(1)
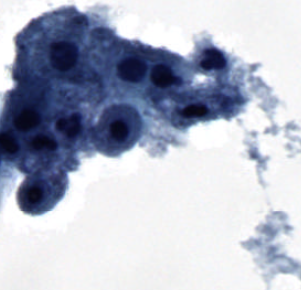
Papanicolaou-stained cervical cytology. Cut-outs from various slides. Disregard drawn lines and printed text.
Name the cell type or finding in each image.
The finding here is parabasal cell(s).
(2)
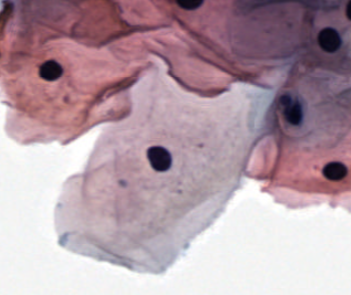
Interpretation: superficial squamous cell(s).
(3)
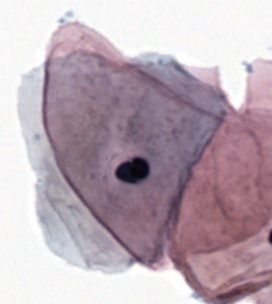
Superficial squamous cell(s). Category: normal cellular component.
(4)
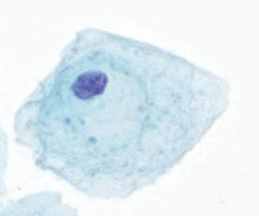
Intermediate squamous cell(s). Category: normal cellular component.
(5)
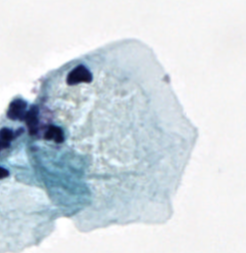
Superficial squamous cell(s). Category: normal cellular component.